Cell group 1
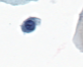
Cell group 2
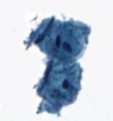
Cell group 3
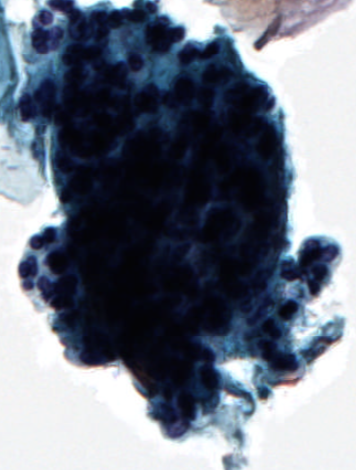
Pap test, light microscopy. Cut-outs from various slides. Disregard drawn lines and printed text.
Cell group 1: atypical glandular cells, not otherwise specified (AGC-NOS)
Cell group 2: shift in flora suggestive of bacterial vaginosis
Cell group 3: polymorphonuclear neutrophil(s)